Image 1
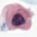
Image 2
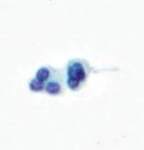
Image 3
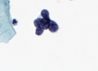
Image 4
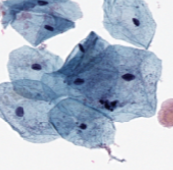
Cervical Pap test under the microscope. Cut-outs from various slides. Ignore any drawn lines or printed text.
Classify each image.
Image 1: low-grade squamous intraepithelial lesion (LSIL)
Image 2: neutrophil(s)
Image 3: HSIL
Image 4: intermediate squamous cell(s)